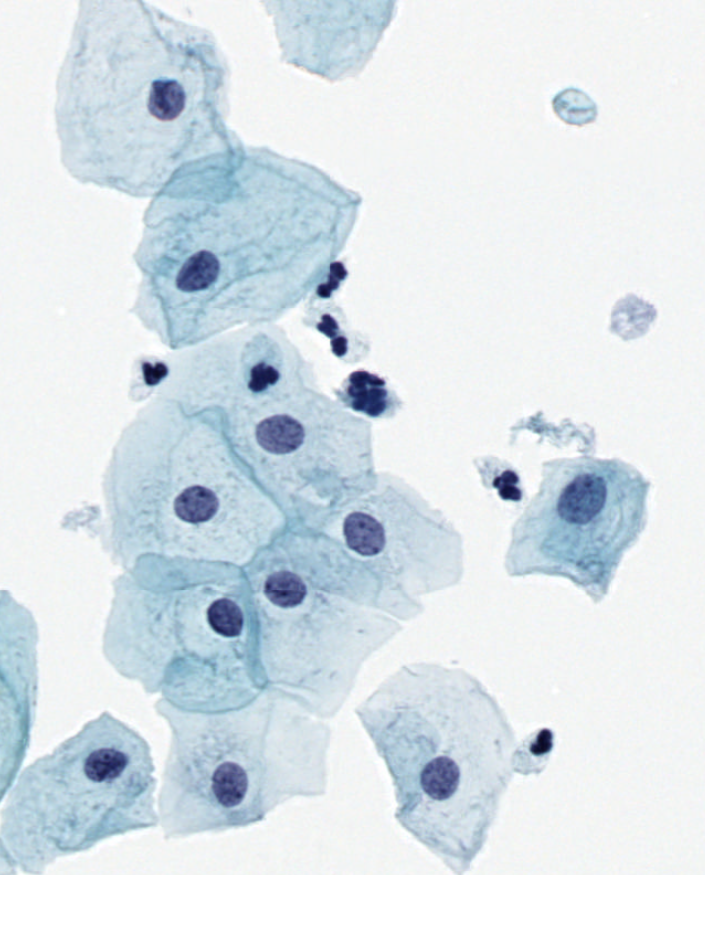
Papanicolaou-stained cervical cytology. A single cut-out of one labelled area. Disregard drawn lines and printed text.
Finding: intermediate squamous cell(s)
Category: normal cellular component